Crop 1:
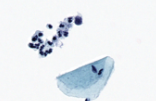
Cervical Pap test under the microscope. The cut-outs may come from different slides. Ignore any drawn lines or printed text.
This shows polymorphonuclear neutrophil(s).
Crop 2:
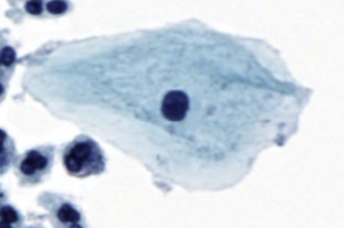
Superficial squamous cell(s). Category: normal cellular component.
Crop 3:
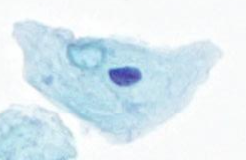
This shows intermediate squamous cell(s).
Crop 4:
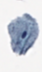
Seen here: intermediate squamous cell(s) (category: normal cellular component).
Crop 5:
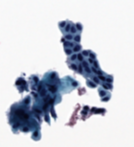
Interpretation: squamous metaplasia.
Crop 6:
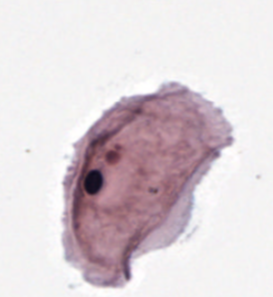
Superficial squamous cell(s). Category: normal cellular component.